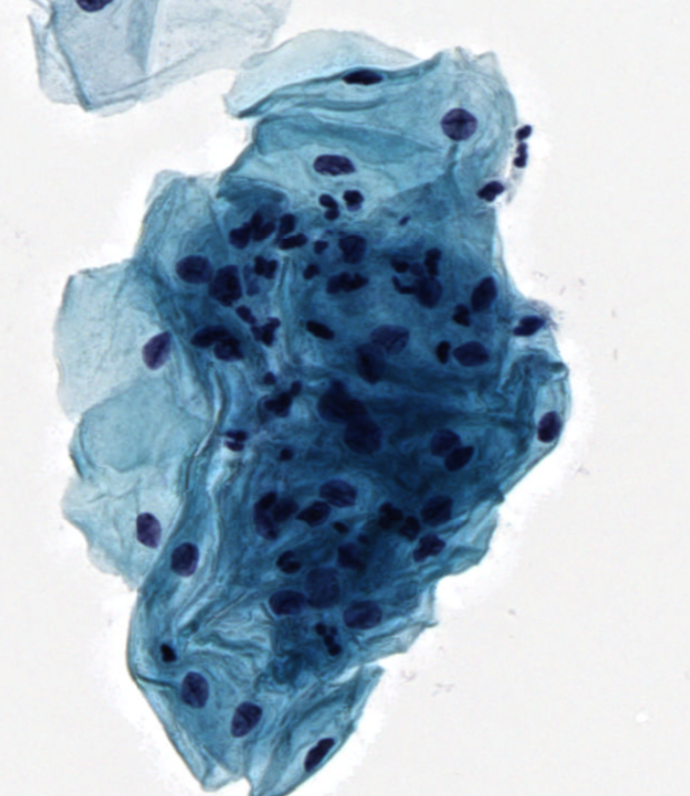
Cervical cytology, Papanicolaou stain.
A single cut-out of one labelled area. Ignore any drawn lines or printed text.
Intermediate squamous cell(s). Category: normal cellular component.